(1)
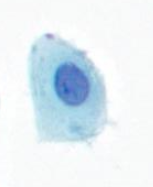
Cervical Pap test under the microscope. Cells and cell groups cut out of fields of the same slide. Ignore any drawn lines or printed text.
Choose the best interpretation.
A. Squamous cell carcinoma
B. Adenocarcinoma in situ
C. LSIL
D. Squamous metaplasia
D. Squamous metaplasia
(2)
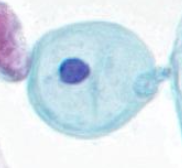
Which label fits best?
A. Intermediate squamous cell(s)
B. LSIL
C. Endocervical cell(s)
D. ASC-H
A. Intermediate squamous cell(s)
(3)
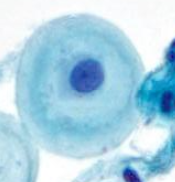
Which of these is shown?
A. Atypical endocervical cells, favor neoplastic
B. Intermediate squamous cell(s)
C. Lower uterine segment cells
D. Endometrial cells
B. Intermediate squamous cell(s)